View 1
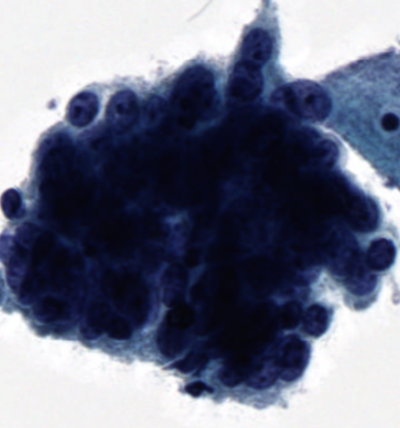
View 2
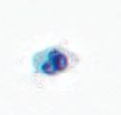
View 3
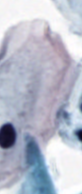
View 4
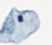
Gynecologic cytology (Pap test).
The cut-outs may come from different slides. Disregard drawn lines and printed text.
View 1: endocervical cell(s)
View 2: neutrophil(s)
View 3: intermediate squamous cell(s)
View 4: intermediate squamous cell(s)